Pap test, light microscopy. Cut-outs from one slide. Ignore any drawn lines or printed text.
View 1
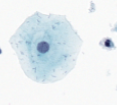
Finding: intermediate squamous cell(s)
Category: normal cellular component
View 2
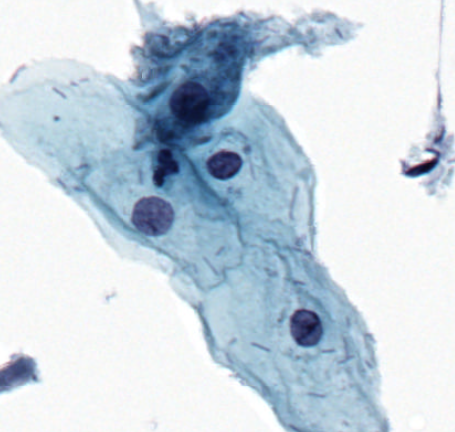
Finding: intermediate squamous cell(s)
Category: normal cellular component
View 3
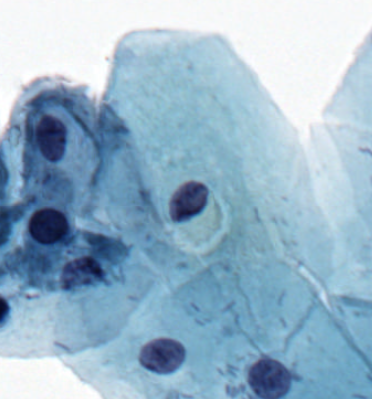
Finding: intermediate squamous cell(s)
Category: normal cellular component
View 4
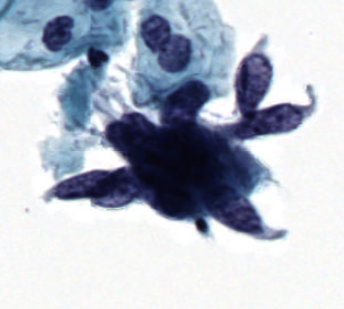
Finding: adenocarcinoma in situ
Category: epithelial cell abnormality, glandular
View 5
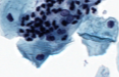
Finding: neutrophil(s)
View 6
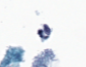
Finding: neutrophil(s)
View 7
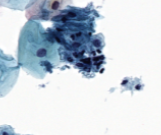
Finding: neutrophil(s)
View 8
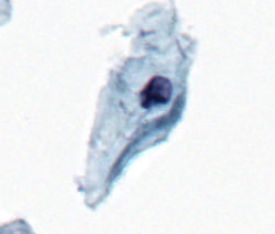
Finding: intermediate squamous cell(s)
Category: normal cellular component